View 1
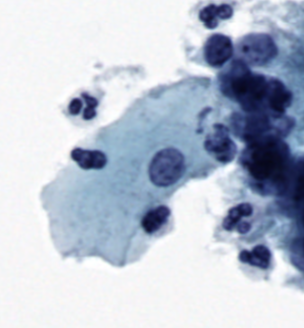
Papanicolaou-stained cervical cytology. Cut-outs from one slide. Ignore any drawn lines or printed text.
Seen here: intermediate squamous cell(s) (category: normal cellular component).
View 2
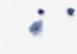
The finding here is Trichomonas vaginalis.